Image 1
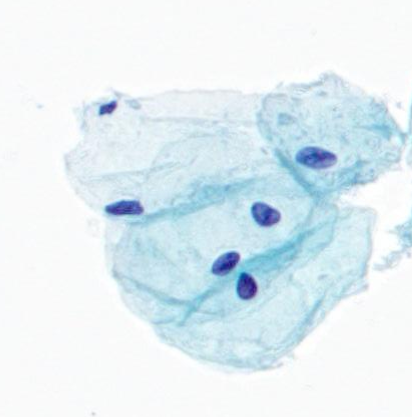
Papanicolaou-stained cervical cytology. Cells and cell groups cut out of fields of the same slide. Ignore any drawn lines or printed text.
The finding here is intermediate squamous cell(s).
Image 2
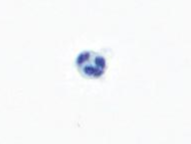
The finding here is neutrophil(s).
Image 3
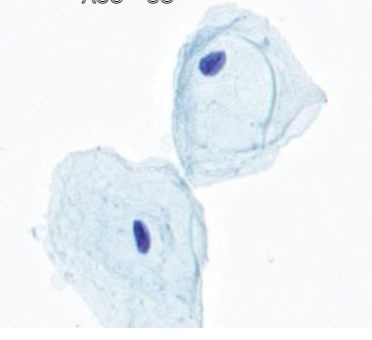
This shows superficial squamous cell(s).